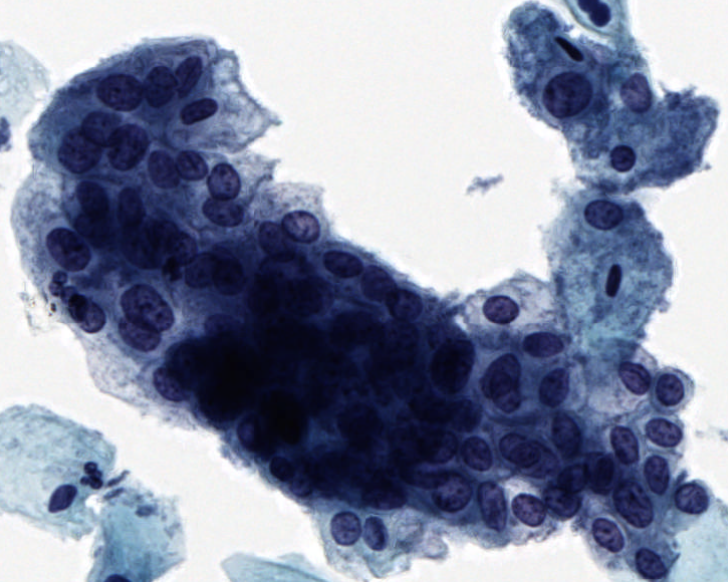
Gynecologic cytology (Pap test).
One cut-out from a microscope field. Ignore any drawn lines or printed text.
The finding here is high-grade squamous intraepithelial lesion (HSIL).